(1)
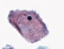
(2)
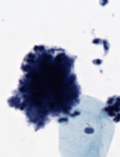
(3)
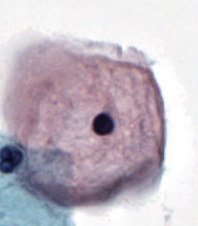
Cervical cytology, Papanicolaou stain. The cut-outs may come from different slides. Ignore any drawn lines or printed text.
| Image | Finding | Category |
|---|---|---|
| 1 | superficial squamous cell(s) | normal cellular component |
| 2 | bacteria morphologically consistent with Actinomyces spp. | organism |
| 3 | superficial squamous cell(s) | normal cellular component |